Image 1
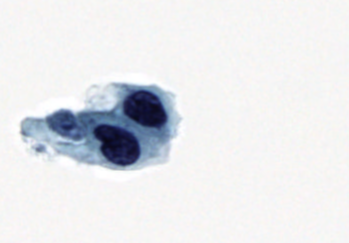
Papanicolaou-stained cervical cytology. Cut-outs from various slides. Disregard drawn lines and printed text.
Seen here: HSIL (category: epithelial cell abnormality, squamous).
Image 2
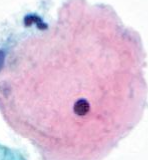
Read as superficial squamous cell(s).
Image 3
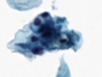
ASC-US. Category: epithelial cell abnormality, squamous.